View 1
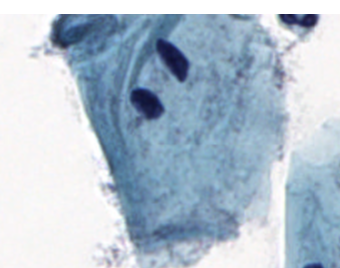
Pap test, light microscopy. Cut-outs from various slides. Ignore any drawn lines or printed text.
{"finding": "superficial squamous cell(s)", "category": "normal cellular component"}
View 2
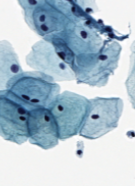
{"finding": "intermediate squamous cell(s)", "category": "normal cellular component"}
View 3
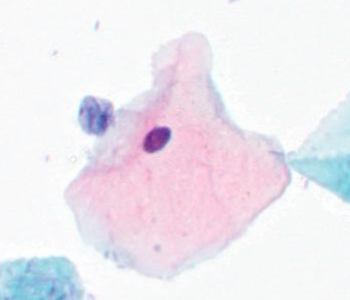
{"finding": "superficial squamous cell(s)", "category": "normal cellular component"}
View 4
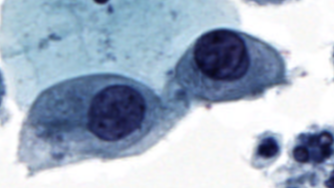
{"finding": "ASC-H", "category": "epithelial cell abnormality, squamous"}
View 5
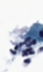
{"finding": "neutrophil(s)"}
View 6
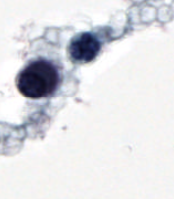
{"finding": "ASC-H", "category": "epithelial cell abnormality, squamous"}